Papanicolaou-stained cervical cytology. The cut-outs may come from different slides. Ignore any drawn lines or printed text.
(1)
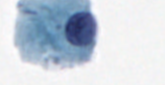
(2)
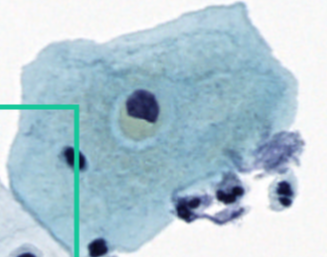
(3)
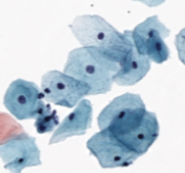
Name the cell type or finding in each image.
Image 1: squamous metaplasia
Image 2: intermediate squamous cell(s)
Image 3: intermediate squamous cell(s)